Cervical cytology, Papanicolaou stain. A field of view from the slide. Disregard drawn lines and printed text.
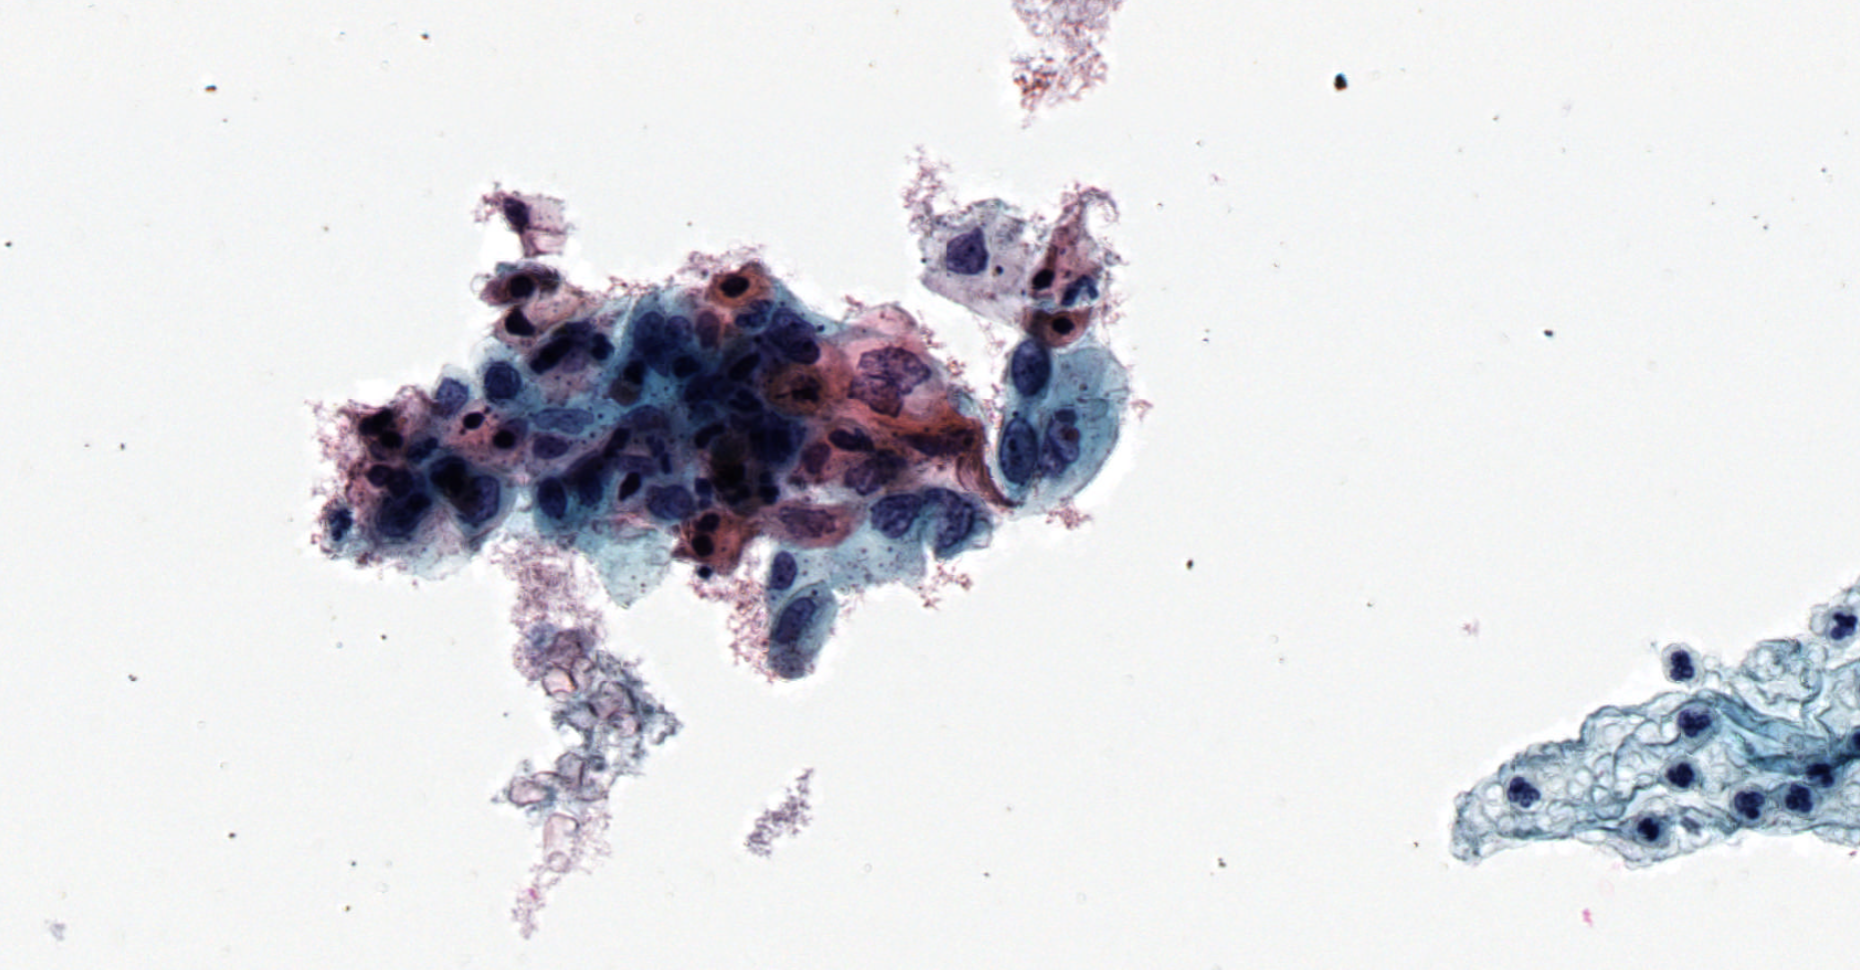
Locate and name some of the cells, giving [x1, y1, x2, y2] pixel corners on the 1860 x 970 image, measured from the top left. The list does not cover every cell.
- [1432, 663, 1858, 918]: neutrophil(s)